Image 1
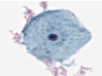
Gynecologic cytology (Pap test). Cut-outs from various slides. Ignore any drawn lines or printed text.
Finding: intermediate squamous cell(s)
Category: normal cellular component
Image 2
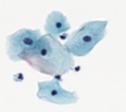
Finding: intermediate squamous cell(s)
Category: normal cellular component
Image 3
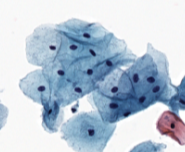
Finding: intermediate squamous cell(s)
Category: normal cellular component
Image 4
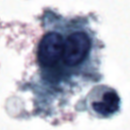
Finding: histiocyte(s)
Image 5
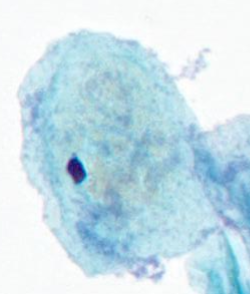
Finding: superficial squamous cell(s)
Category: normal cellular component